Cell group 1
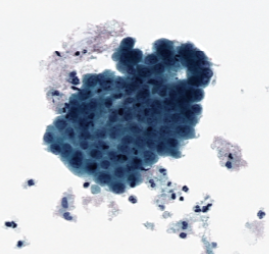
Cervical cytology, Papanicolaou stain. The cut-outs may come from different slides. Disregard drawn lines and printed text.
Read as endocervical cell(s).
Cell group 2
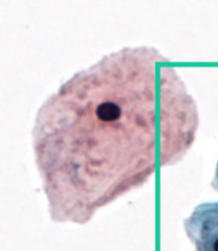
Seen here: superficial squamous cell(s) (category: normal cellular component).
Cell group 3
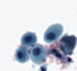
Seen here: basal cell(s) (category: normal cellular component).